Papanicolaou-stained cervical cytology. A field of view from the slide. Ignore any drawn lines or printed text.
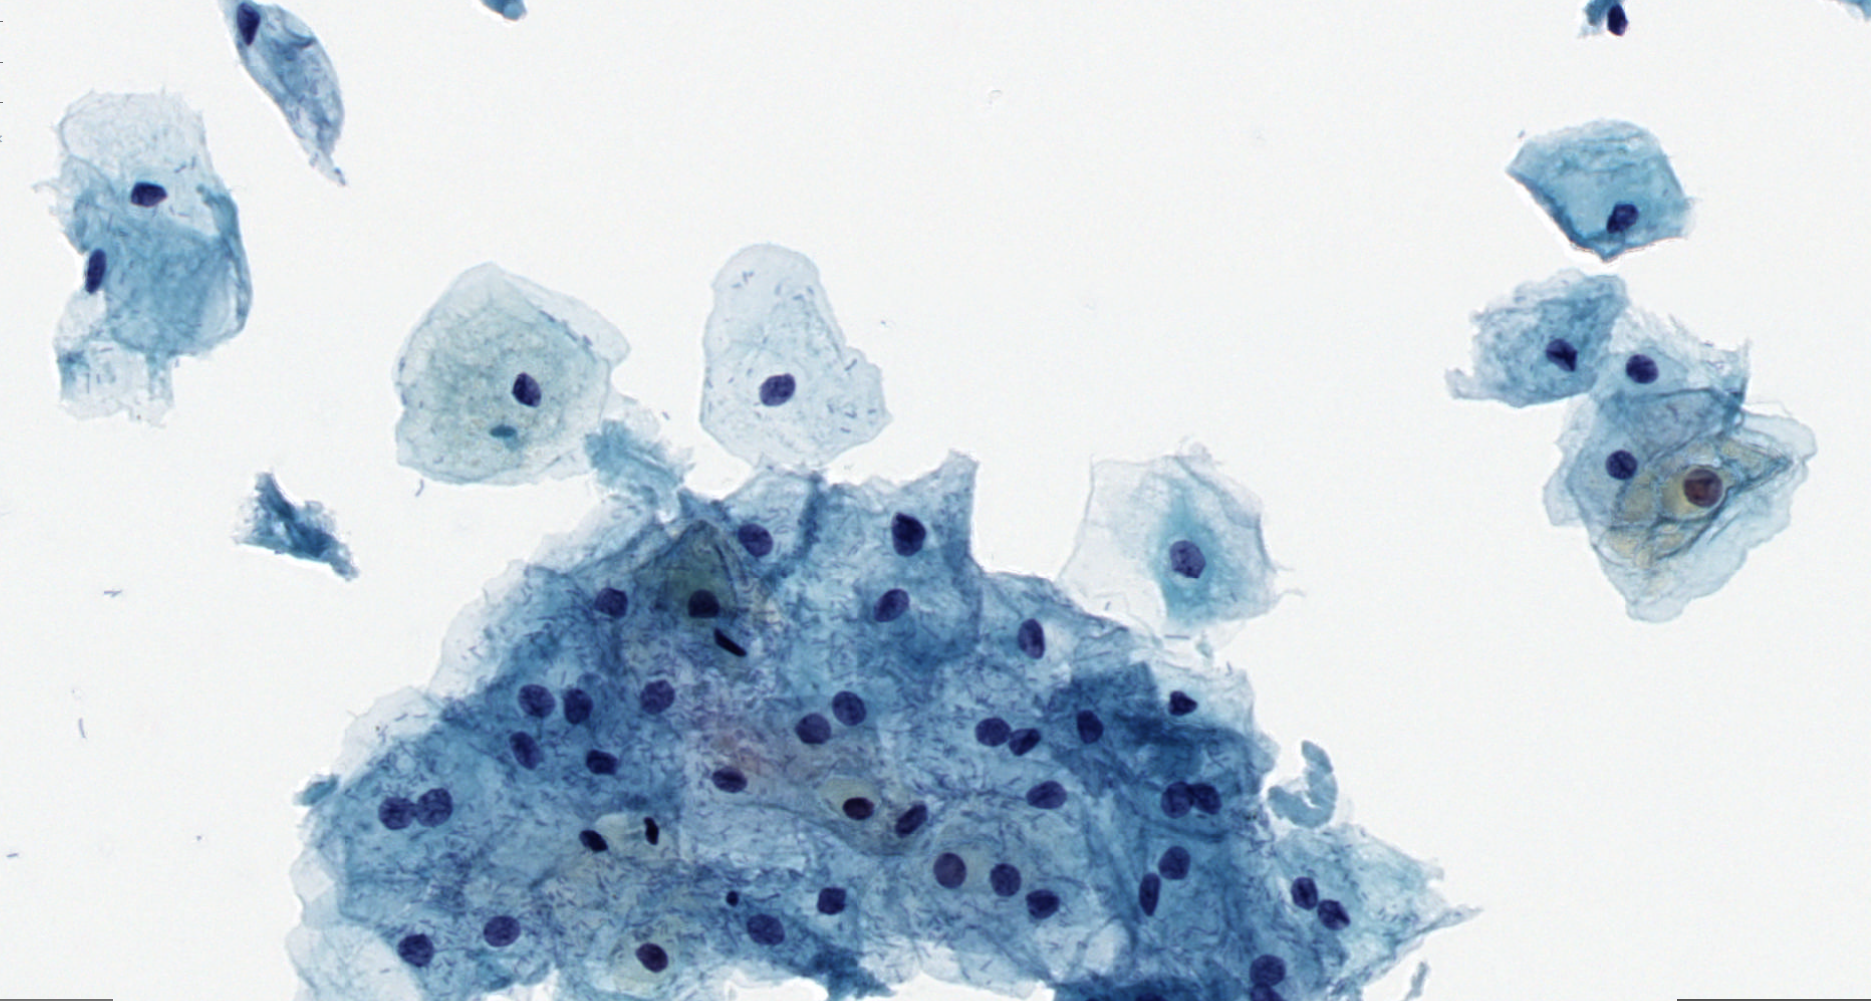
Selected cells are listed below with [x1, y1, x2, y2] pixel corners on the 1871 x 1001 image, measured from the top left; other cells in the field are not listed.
1. Intermediate squamous cell(s): [349, 204, 950, 517]